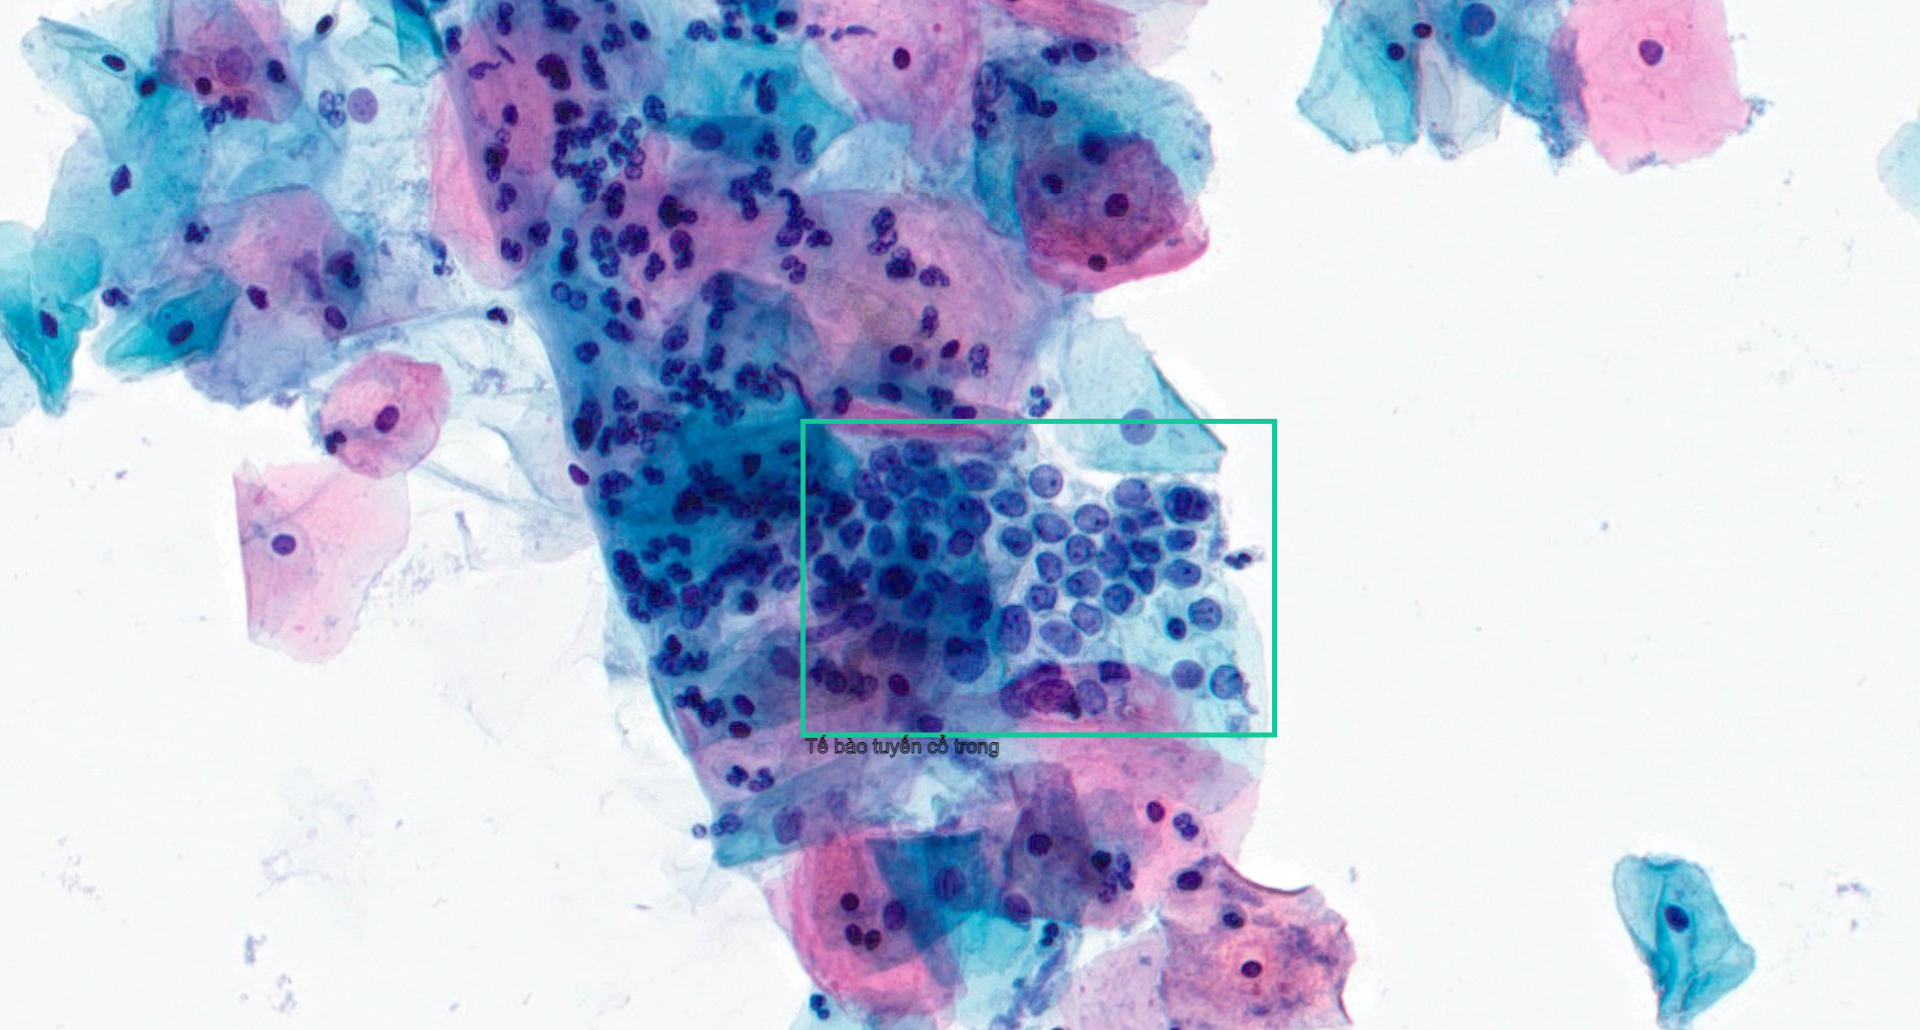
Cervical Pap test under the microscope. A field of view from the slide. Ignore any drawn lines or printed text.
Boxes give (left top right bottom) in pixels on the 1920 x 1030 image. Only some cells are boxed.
Superficial squamous cell(s) at (284 336 469 491)
Endocervical cell(s) at (803 421 1275 735)
Intermediate squamous cell(s) at (1586 837 1798 1028)